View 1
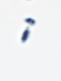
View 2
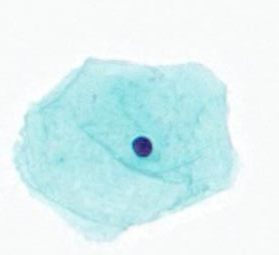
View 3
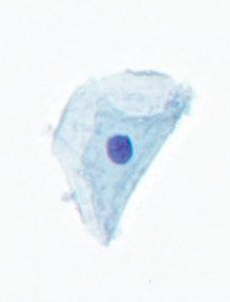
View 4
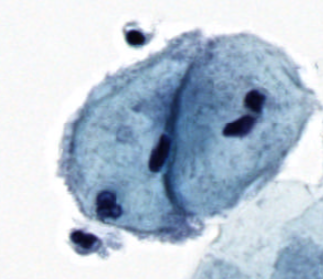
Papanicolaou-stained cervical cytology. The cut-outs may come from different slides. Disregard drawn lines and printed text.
{"view_1": "endocervical cell(s)", "view_2": "superficial squamous cell(s)", "view_3": "intermediate squamous cell(s)", "view_4": "superficial squamous cell(s)"}